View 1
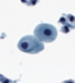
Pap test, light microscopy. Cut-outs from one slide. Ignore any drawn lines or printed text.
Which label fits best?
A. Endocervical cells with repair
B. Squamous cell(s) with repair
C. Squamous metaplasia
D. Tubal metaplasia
C. Squamous metaplasia
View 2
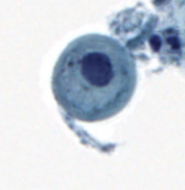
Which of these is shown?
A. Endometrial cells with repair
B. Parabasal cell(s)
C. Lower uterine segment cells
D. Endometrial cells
B. Parabasal cell(s)
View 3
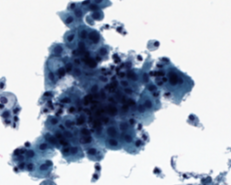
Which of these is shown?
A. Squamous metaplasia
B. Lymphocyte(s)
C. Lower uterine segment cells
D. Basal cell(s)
A. Squamous metaplasia